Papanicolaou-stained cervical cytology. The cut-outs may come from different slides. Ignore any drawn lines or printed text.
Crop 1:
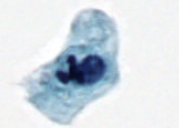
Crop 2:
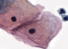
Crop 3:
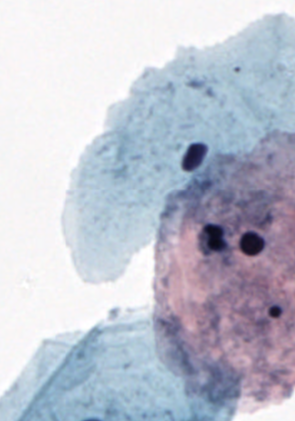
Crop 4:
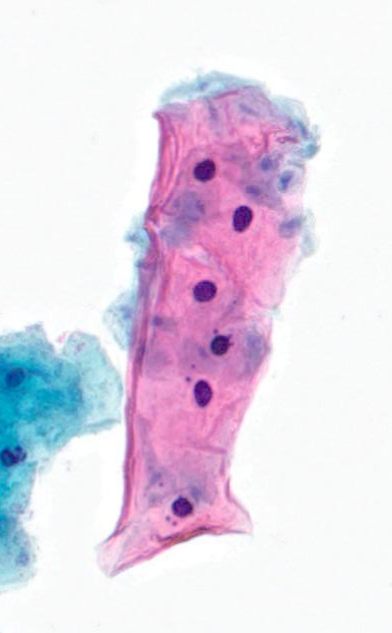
Crop 1: intermediate squamous cell(s)
Crop 2: superficial squamous cell(s)
Crop 3: superficial squamous cell(s)
Crop 4: Trichomonas vaginalis